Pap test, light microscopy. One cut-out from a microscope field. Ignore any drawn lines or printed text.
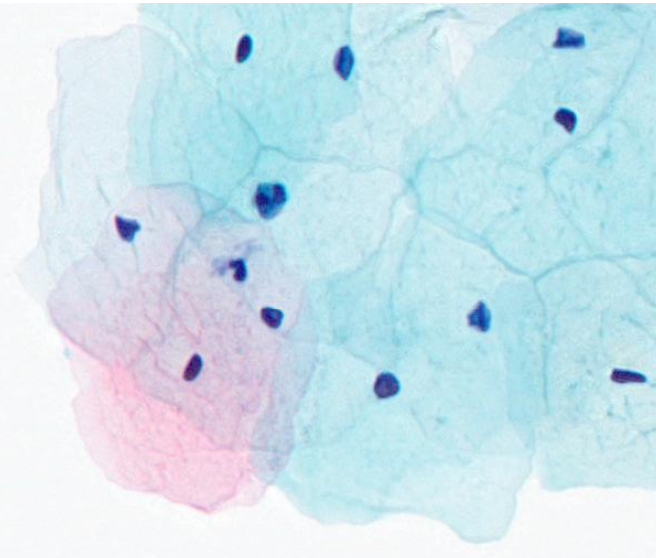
Seen here: superficial squamous cell(s) (category: normal cellular component).